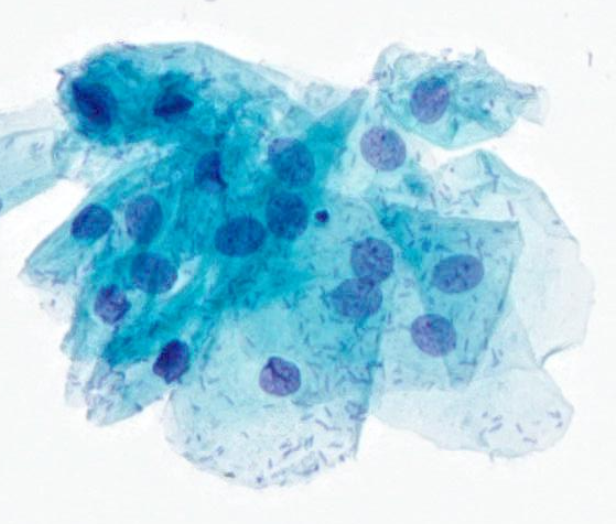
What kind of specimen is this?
Cervical cytology, Papanicolaou stain.
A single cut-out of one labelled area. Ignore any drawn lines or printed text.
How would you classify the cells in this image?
Intermediate squamous cell(s). Category: normal cellular component.